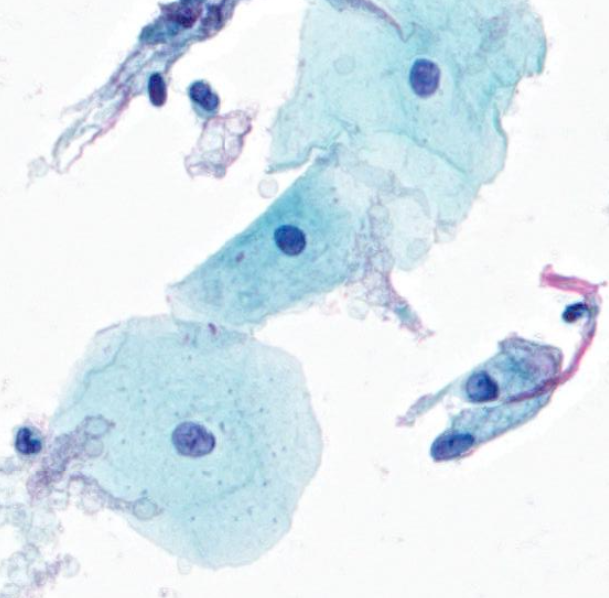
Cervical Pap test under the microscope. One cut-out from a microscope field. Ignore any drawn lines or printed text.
Interpretation: intermediate squamous cell(s).